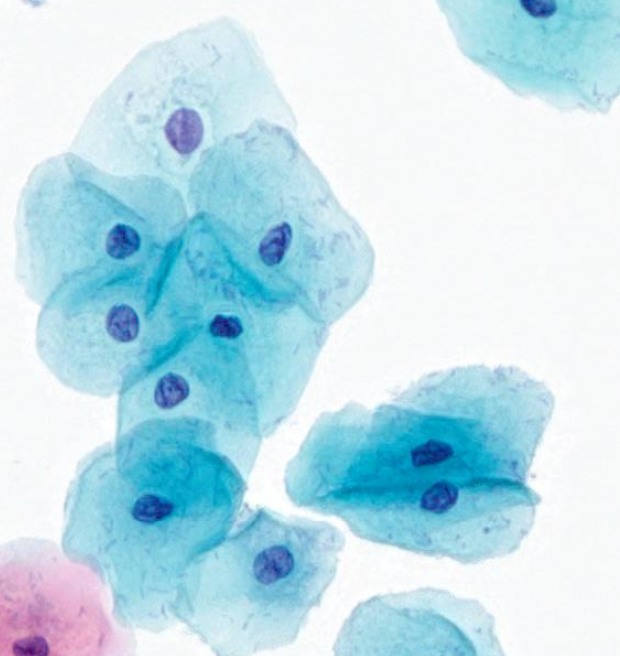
Gynecologic cytology (Pap test).
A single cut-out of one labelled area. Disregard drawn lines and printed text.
Intermediate squamous cell(s).